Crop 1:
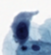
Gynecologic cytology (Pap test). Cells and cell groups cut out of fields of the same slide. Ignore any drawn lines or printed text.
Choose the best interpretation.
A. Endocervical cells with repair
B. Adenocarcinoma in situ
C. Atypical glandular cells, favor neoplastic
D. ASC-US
D. ASC-US
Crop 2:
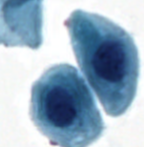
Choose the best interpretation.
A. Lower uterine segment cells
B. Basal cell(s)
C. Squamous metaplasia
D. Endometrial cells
C. Squamous metaplasia